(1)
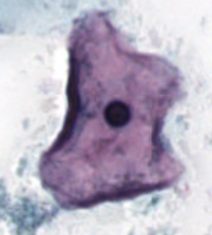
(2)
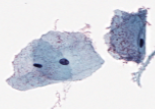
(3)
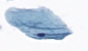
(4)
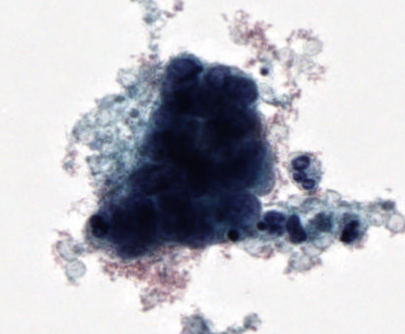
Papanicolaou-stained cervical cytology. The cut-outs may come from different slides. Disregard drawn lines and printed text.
Image 1: superficial squamous cell(s)
Image 2: intermediate squamous cell(s)
Image 3: superficial squamous cell(s)
Image 4: atypical glandular cells, not otherwise specified (AGC-NOS)